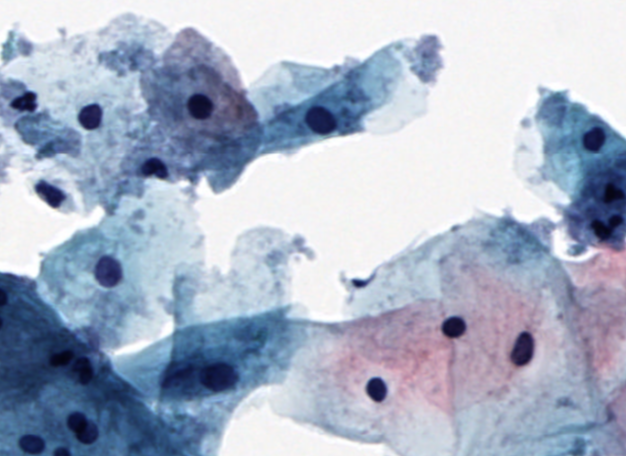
Cervical Pap test under the microscope.
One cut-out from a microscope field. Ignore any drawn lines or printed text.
Read as Gardnerella vaginalis (shift in flora suggestive of bacterial vaginosis).